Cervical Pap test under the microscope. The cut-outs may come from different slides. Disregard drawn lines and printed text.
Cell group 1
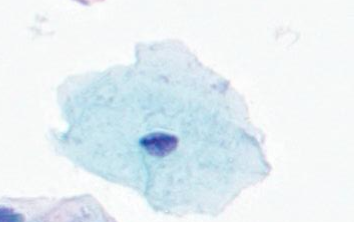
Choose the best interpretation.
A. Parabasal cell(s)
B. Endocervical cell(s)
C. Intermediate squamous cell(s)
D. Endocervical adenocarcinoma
C. Intermediate squamous cell(s)
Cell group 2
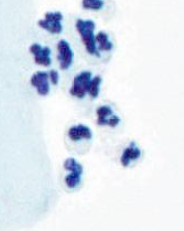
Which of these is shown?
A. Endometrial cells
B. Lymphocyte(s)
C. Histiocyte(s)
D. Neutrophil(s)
D. Neutrophil(s)